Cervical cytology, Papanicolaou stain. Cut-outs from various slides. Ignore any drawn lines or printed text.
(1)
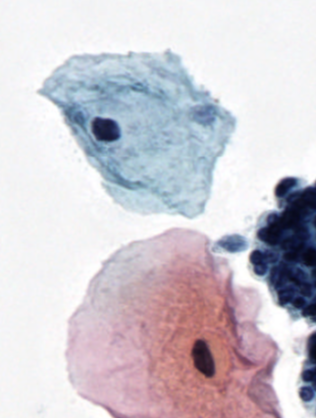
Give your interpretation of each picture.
Superficial squamous cell(s). Category: normal cellular component.
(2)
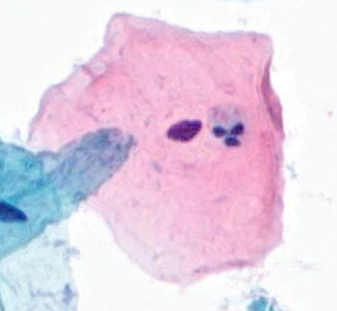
Interpretation: superficial squamous cell(s).
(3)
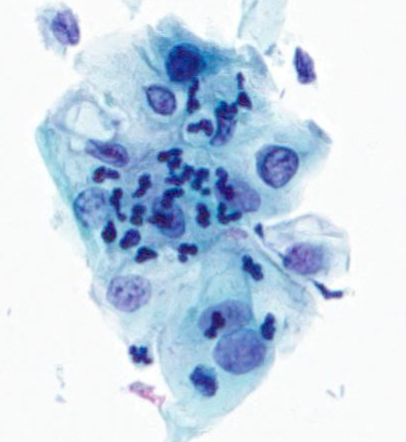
Atypical squamous cells of undetermined significance (ASC-US). Category: epithelial cell abnormality, squamous.
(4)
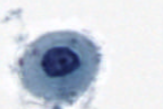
Seen here: atypical squamous cells, cannot exclude HSIL (ASC-H) (category: epithelial cell abnormality, squamous).
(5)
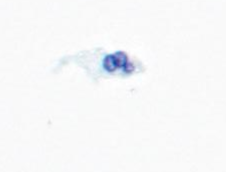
Polymorphonuclear neutrophil(s).